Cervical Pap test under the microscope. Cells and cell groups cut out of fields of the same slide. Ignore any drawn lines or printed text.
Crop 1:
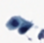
Interpretation: squamous metaplasia.
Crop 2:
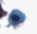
Seen here: squamous metaplasia (category: non-neoplastic finding).
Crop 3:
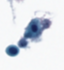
Read as squamous metaplasia.
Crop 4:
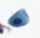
Squamous metaplasia.
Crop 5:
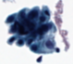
Seen here: squamous metaplasia (category: non-neoplastic finding).